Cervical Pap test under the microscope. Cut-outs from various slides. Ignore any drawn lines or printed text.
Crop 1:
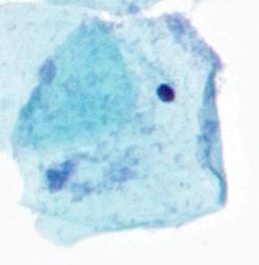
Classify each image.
Superficial squamous cell(s).
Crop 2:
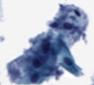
Seen here: Gardnerella vaginalis (category: organism).
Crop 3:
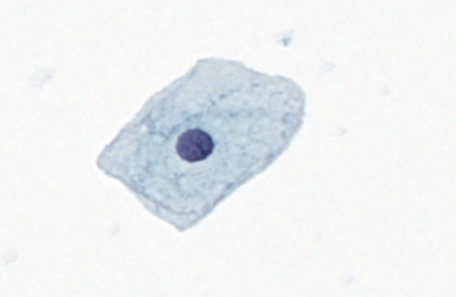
The finding here is intermediate squamous cell(s).